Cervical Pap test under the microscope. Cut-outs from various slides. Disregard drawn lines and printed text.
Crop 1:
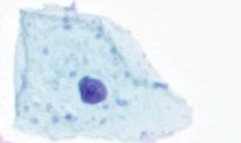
Interpretation: intermediate squamous cell(s).
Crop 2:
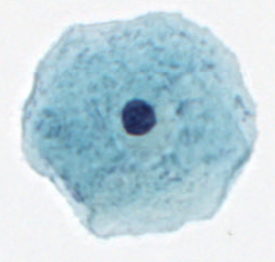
This shows intermediate squamous cell(s).
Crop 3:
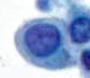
Read as HSIL.
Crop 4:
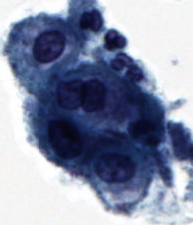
ASC-H. Category: epithelial cell abnormality, squamous.
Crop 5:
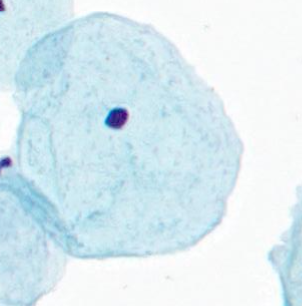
The finding here is superficial squamous cell(s).
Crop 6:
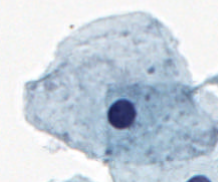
Seen here: superficial squamous cell(s) (category: normal cellular component).
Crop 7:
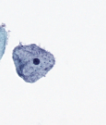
Seen here: Gardnerella vaginalis (category: organism).
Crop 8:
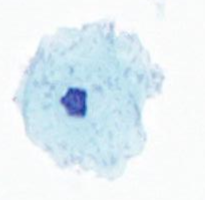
Interpretation: intermediate squamous cell(s).